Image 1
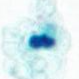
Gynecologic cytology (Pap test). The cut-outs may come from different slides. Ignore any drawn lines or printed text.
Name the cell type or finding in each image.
Read as neutrophil(s).
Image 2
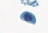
Interpretation: parabasal cell(s).
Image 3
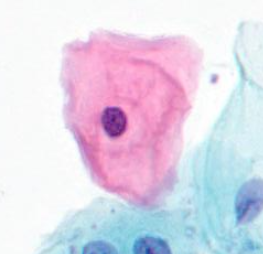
Read as ASC-US.
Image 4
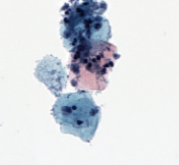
Interpretation: Gardnerella vaginalis.
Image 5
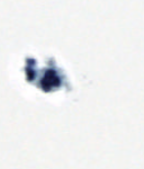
Neutrophil(s).